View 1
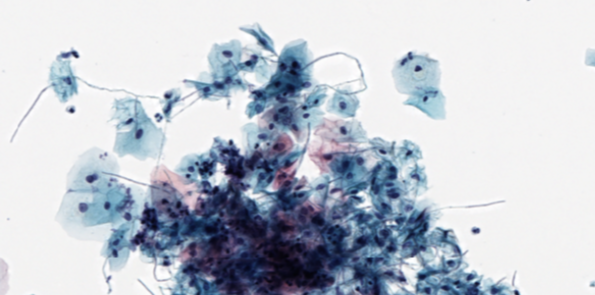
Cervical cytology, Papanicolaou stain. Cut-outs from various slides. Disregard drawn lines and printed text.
Finding: fungal organisms morphologically consistent with Candida spp.
Category: organism
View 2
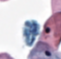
Finding: Trichomonas vaginalis
Category: organism
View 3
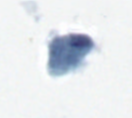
Finding: Trichomonas vaginalis
Category: organism
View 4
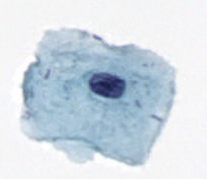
Finding: intermediate squamous cell(s)
Category: normal cellular component
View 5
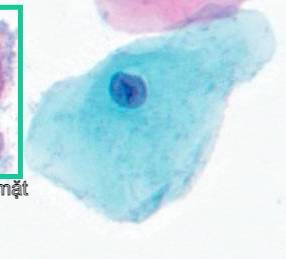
Finding: intermediate squamous cell(s)
Category: normal cellular component
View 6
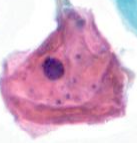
Finding: superficial squamous cell(s)
Category: normal cellular component
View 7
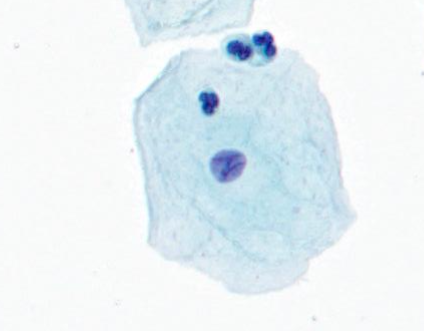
Finding: intermediate squamous cell(s)
Category: normal cellular component
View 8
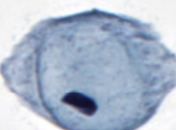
Finding: superficial squamous cell(s)
Category: normal cellular component